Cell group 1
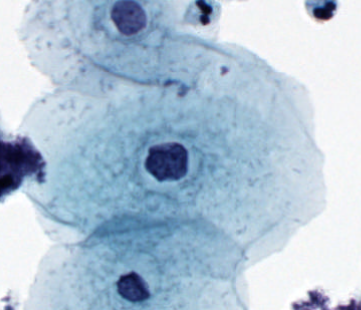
Cervical cytology, Papanicolaou stain.
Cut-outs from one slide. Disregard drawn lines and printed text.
The finding here is squamous cell(s) with a perinuclear halo.
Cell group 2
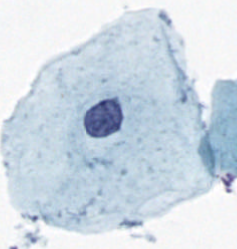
Intermediate squamous cell(s).